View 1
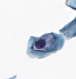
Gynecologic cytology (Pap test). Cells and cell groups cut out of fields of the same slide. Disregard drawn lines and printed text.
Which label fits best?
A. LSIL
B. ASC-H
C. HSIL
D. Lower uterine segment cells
A. LSIL
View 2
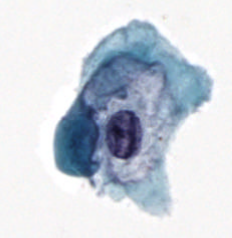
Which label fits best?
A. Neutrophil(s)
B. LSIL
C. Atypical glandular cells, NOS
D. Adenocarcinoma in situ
B. LSIL
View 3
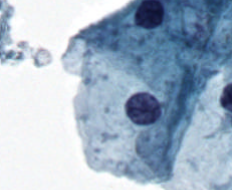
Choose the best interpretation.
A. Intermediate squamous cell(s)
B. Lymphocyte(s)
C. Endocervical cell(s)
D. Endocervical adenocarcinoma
A. Intermediate squamous cell(s)